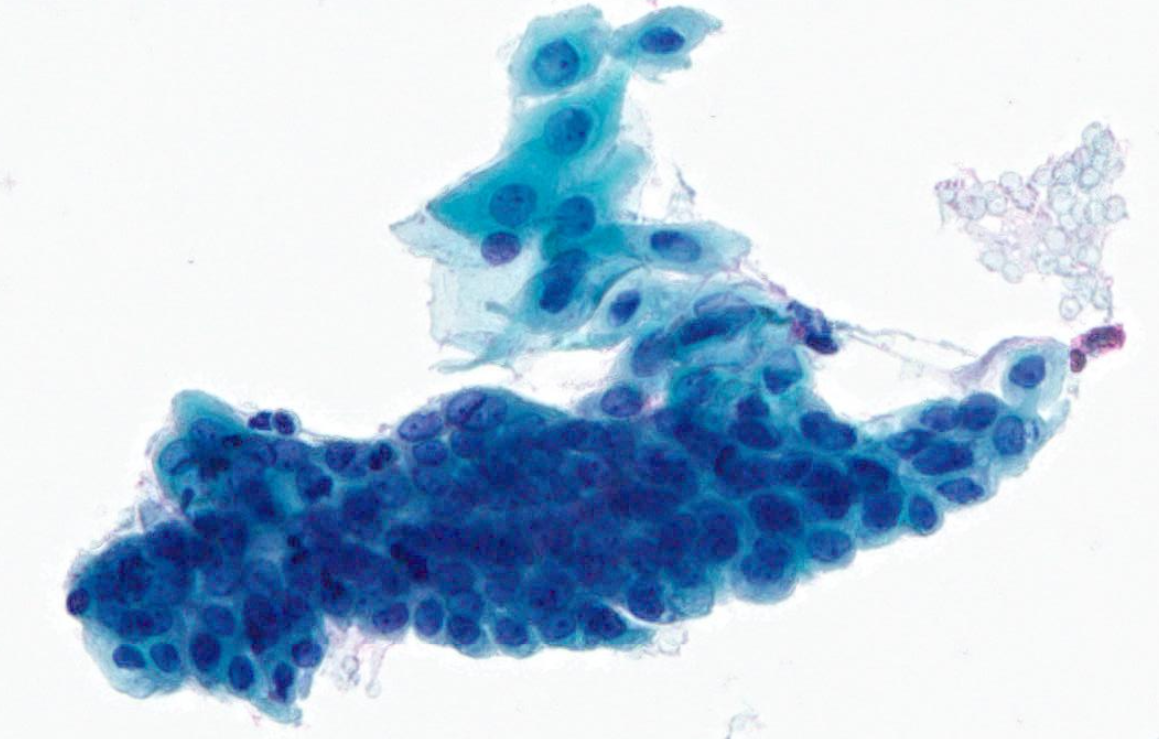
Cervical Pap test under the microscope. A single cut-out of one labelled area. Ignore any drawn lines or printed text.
Finding: squamous metaplasia
Category: non-neoplastic finding